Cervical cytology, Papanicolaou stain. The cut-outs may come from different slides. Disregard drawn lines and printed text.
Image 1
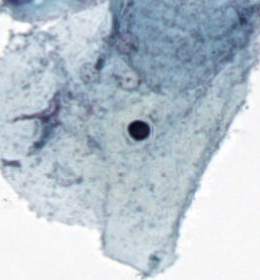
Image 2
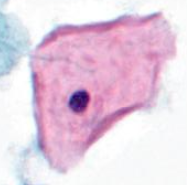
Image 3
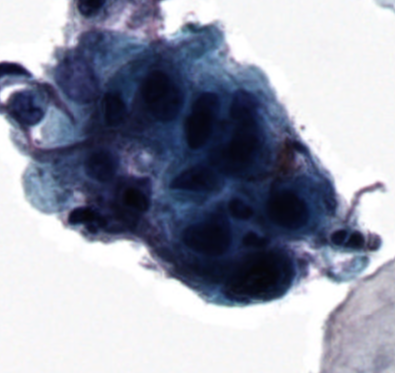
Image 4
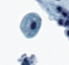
Image 1: superficial squamous cell(s)
Image 2: superficial squamous cell(s)
Image 3: squamous metaplasia
Image 4: squamous metaplasia